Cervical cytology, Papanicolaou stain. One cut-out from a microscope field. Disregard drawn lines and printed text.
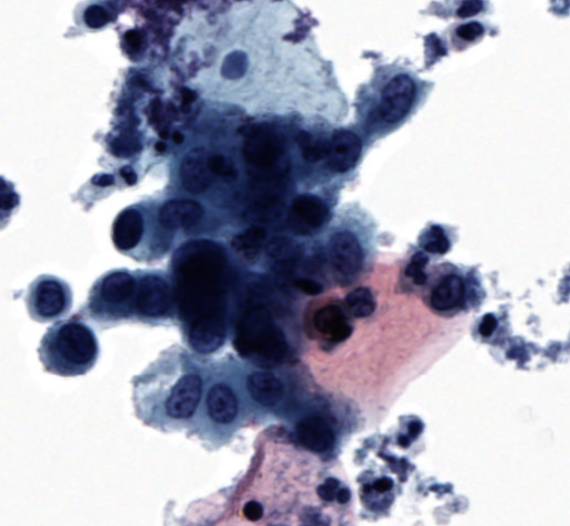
This shows ASC-H.